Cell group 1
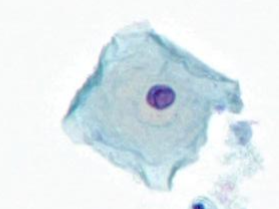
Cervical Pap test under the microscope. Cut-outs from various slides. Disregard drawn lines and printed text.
Finding: superficial squamous cell(s)
Category: normal cellular component
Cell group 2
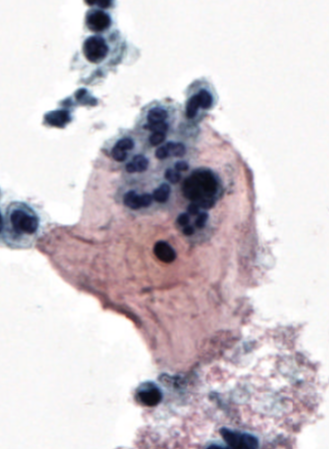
Finding: superficial squamous cell(s)
Category: normal cellular component
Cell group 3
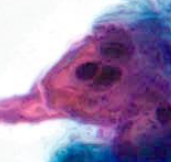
Finding: superficial squamous cell(s)
Category: normal cellular component